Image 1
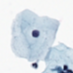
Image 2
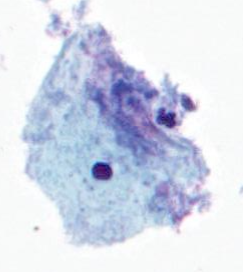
Cervical cytology, Papanicolaou stain.
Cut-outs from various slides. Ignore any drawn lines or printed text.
{"image_1": "superficial squamous cell(s)", "image_2": "Gardnerella vaginalis"}